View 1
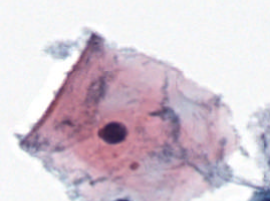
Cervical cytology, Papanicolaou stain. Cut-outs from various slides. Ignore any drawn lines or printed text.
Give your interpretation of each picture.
Superficial squamous cell(s).
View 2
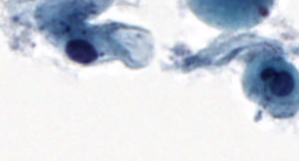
Read as endocervical cell(s).
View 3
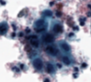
Parabasal cell(s).
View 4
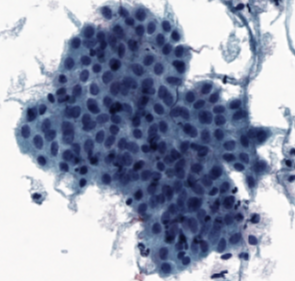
Interpretation: parabasal cell(s).
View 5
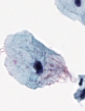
Read as intermediate squamous cell(s).
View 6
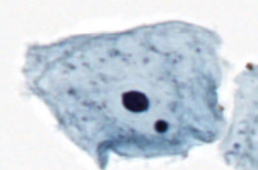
Superficial squamous cell(s). Category: normal cellular component.
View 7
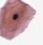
Read as superficial squamous cell(s).
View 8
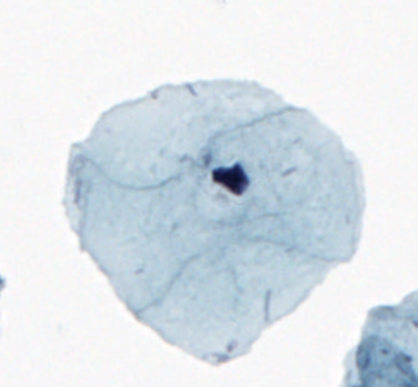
Seen here: superficial squamous cell(s) (category: normal cellular component).